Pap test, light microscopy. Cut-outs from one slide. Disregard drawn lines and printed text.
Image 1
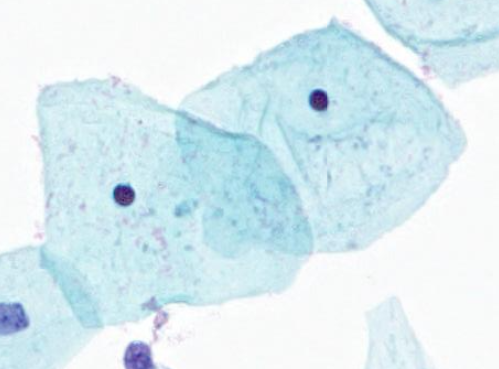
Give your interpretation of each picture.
Interpretation: superficial squamous cell(s).
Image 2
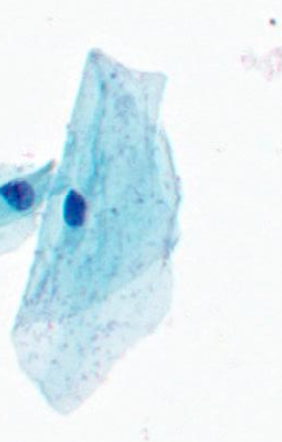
This shows superficial squamous cell(s).
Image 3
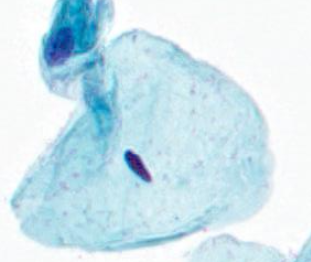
The finding here is superficial squamous cell(s).
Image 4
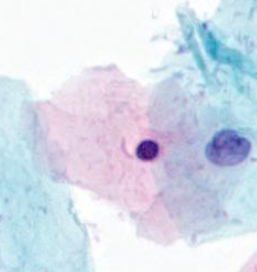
The finding here is superficial squamous cell(s).
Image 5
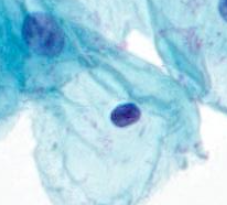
This shows superficial squamous cell(s).